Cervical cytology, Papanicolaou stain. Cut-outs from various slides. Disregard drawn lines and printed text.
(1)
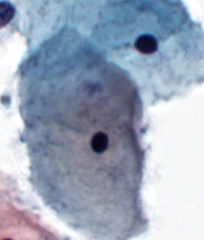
{"finding": "superficial squamous cell(s)", "category": "normal cellular component"}
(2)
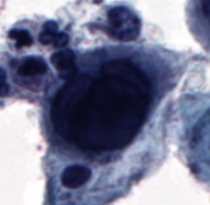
{"finding": "HSV-infected cell(s)", "category": "organism"}
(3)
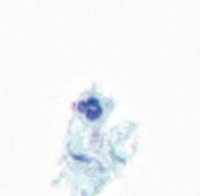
{"finding": "neutrophil(s)"}
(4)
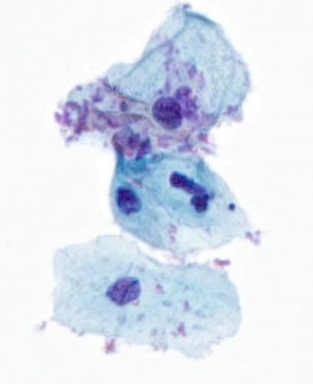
{"finding": "intermediate squamous cell(s)", "category": "normal cellular component"}
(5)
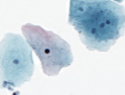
{"finding": "superficial squamous cell(s)", "category": "normal cellular component"}
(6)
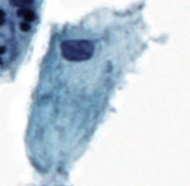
{"finding": "superficial squamous cell(s)", "category": "normal cellular component"}